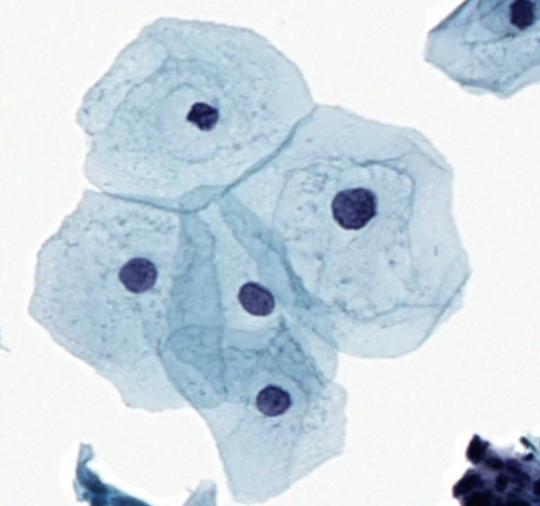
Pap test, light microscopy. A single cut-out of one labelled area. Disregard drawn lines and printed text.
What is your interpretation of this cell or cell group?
This shows intermediate squamous cell(s).